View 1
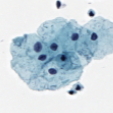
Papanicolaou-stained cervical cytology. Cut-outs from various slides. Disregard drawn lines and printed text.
Interpretation: intermediate squamous cell(s).
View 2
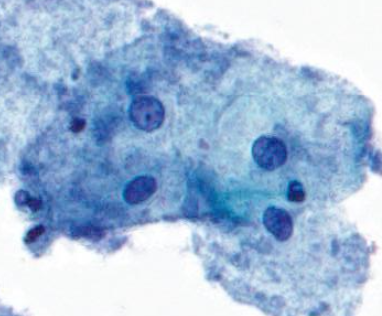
The finding here is shift in flora suggestive of bacterial vaginosis.
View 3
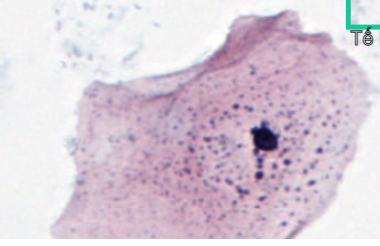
Interpretation: superficial squamous cell(s).
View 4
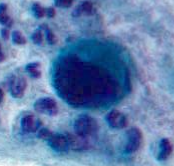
Seen here: squamous cell carcinoma (category: epithelial cell abnormality, squamous).
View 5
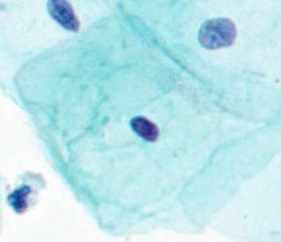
Seen here: ASC-US (category: epithelial cell abnormality, squamous).
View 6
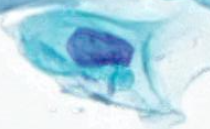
Low-grade squamous intraepithelial lesion (LSIL).